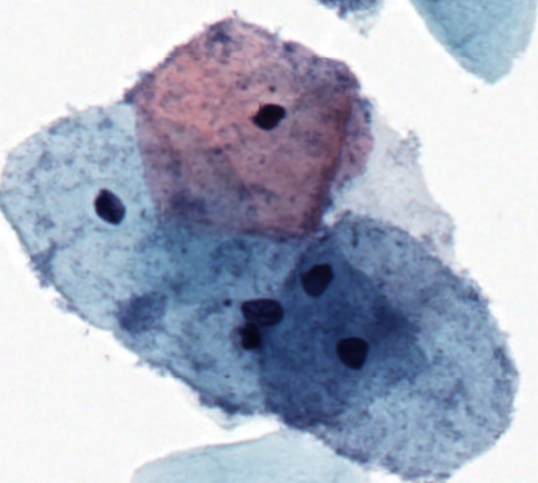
Pap test, light microscopy.
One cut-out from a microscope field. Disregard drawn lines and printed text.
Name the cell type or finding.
Read as Gardnerella vaginalis.